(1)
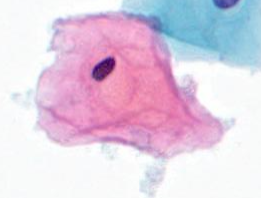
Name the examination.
Pap test, light microscopy.
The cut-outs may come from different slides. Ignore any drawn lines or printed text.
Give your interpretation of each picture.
Read as superficial squamous cell(s).
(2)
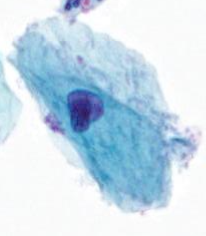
Intermediate squamous cell(s).
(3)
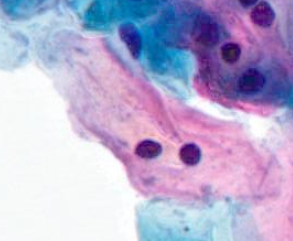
Read as superficial squamous cell(s).
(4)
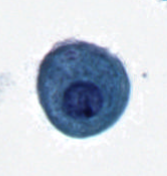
Interpretation: parabasal cell(s).
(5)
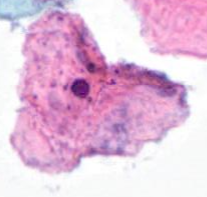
Seen here: superficial squamous cell(s) (category: normal cellular component).